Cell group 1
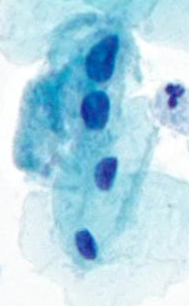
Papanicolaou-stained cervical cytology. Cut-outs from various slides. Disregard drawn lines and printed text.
The finding here is atypical squamous cells of undetermined significance (ASC-US).
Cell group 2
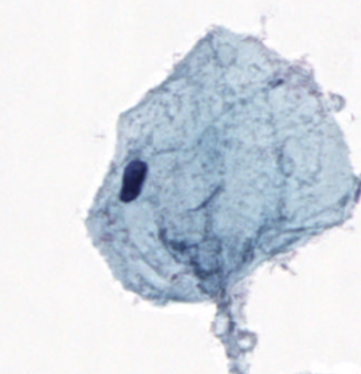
Interpretation: superficial squamous cell(s).
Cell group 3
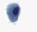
Parabasal cell(s).
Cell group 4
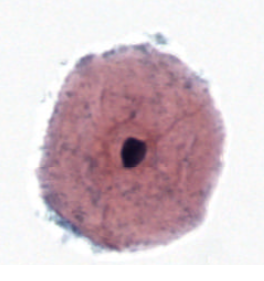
Read as superficial squamous cell(s).
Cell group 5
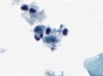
Trichomonas vaginalis.